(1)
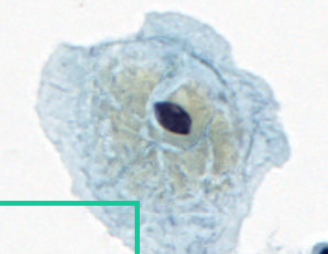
Papanicolaou-stained cervical cytology.
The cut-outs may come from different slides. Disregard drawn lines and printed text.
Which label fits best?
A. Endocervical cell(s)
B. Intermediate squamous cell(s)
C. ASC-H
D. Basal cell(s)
B. Intermediate squamous cell(s)
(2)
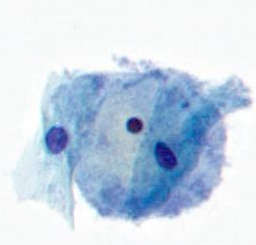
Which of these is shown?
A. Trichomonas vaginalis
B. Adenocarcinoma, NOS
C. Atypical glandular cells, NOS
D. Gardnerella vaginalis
D. Gardnerella vaginalis
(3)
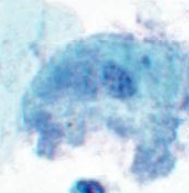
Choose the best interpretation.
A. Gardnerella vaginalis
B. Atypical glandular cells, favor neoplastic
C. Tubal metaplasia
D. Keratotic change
A. Gardnerella vaginalis